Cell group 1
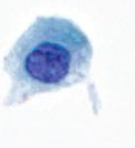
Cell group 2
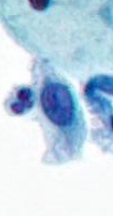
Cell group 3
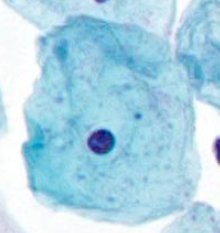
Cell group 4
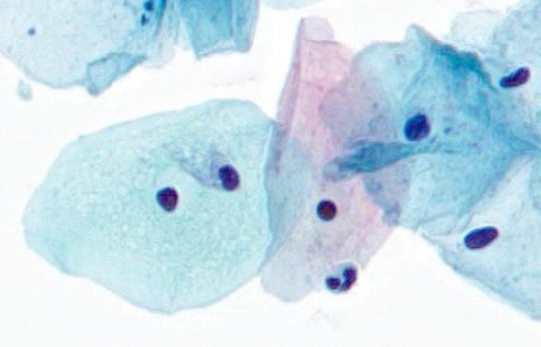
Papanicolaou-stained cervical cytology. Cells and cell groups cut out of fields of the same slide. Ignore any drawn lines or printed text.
Cell group 1: ASC-H
Cell group 2: squamous metaplasia
Cell group 3: superficial squamous cell(s)
Cell group 4: superficial squamous cell(s)